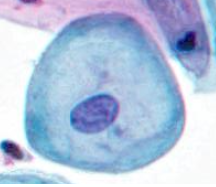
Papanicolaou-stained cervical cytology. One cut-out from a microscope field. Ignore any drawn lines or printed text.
{"finding": "parabasal cell(s)", "category": "normal cellular component"}